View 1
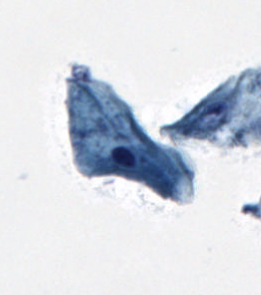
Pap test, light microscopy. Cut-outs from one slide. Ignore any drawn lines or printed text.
Interpretation: intermediate squamous cell(s).
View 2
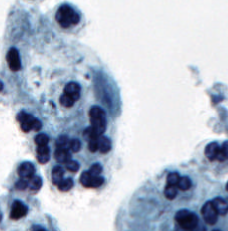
The finding here is Trichomonas vaginalis.
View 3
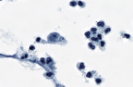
Interpretation: Trichomonas vaginalis.
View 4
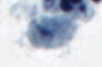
Read as Trichomonas vaginalis.
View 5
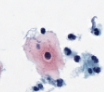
Squamous cell(s) with a perinuclear halo.